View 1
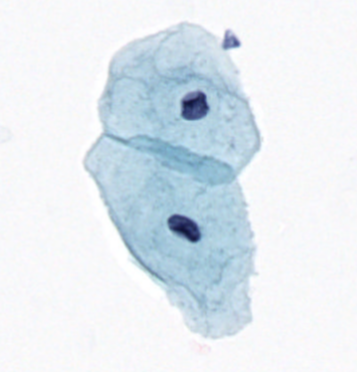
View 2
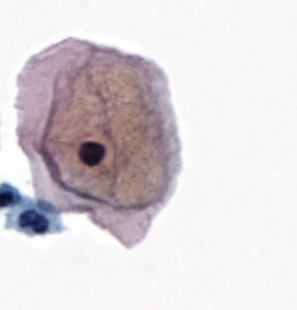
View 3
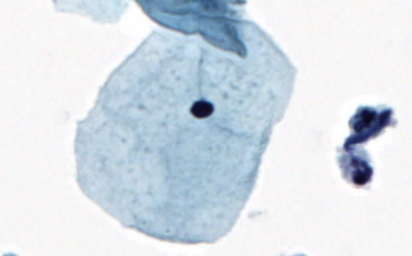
Cervical Pap test under the microscope.
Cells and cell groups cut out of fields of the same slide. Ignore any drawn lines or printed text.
View 1: intermediate squamous cell(s)
View 2: superficial squamous cell(s)
View 3: superficial squamous cell(s)